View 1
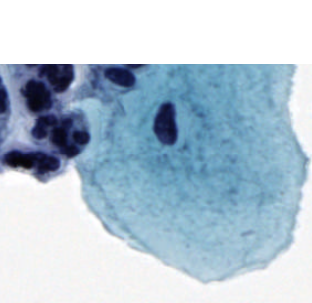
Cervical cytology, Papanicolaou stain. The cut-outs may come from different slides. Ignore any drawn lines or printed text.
The finding here is intermediate squamous cell(s).
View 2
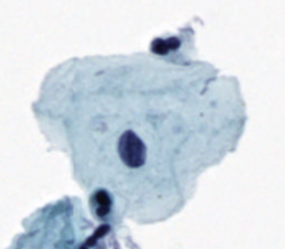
Interpretation: intermediate squamous cell(s).